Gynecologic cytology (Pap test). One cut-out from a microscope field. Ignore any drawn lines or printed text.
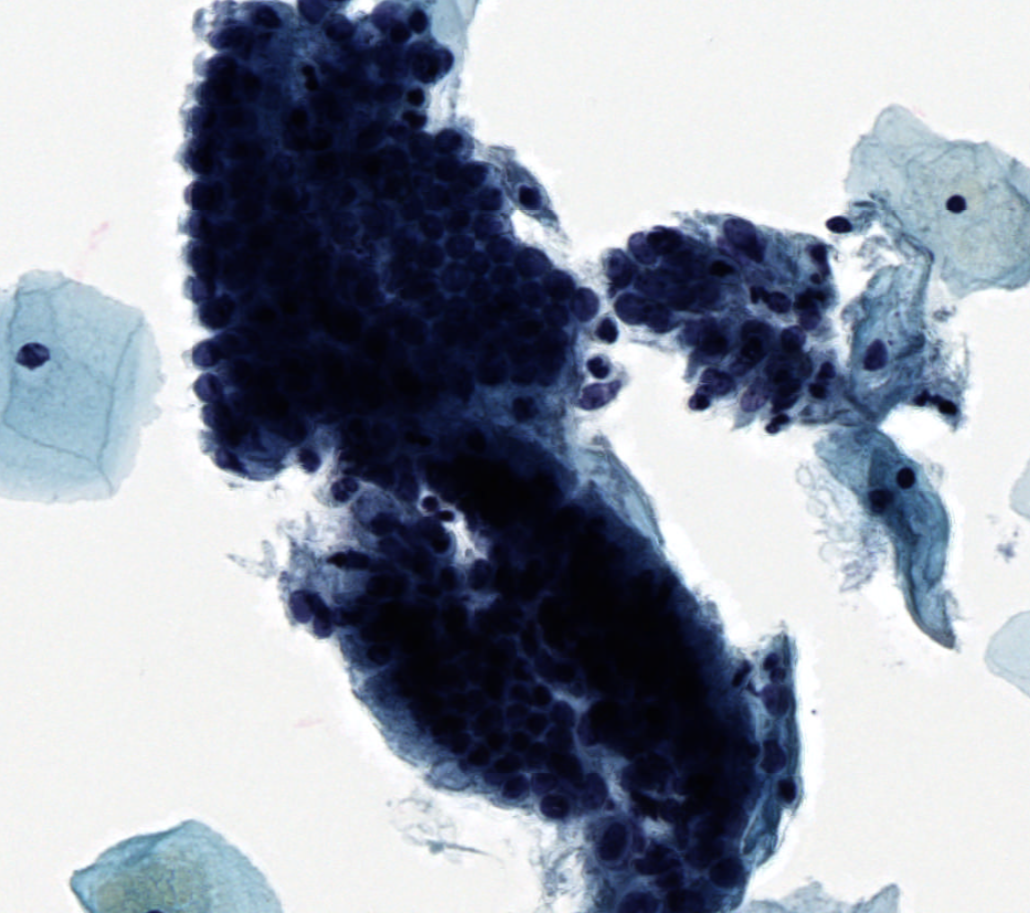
Finding: endocervical cell(s)
Category: normal cellular component